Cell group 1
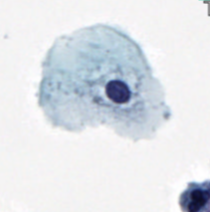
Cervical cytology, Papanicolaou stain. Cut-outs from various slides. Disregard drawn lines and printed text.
Intermediate squamous cell(s). Category: normal cellular component.
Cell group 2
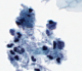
Neutrophil(s).